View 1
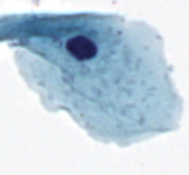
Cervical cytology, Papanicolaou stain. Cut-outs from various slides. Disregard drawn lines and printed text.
Finding: superficial squamous cell(s)
Category: normal cellular component
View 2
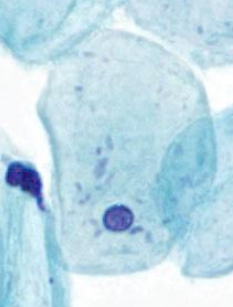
Finding: intermediate squamous cell(s)
Category: normal cellular component
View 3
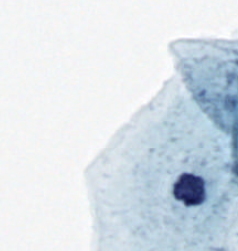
Finding: superficial squamous cell(s)
Category: normal cellular component
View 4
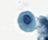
Finding: squamous metaplasia
Category: non-neoplastic finding